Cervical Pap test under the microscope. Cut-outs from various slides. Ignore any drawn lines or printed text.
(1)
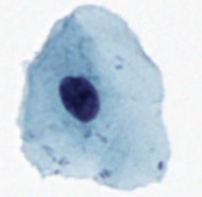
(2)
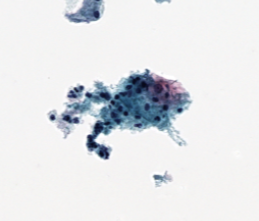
Image 1: intermediate squamous cell(s)
Image 2: polymorphonuclear neutrophil(s)